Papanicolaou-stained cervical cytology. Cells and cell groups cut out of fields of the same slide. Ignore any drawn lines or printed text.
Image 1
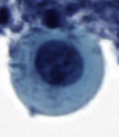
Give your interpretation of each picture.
Interpretation: parabasal cell(s).
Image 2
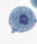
Seen here: parabasal cell(s) (category: normal cellular component).
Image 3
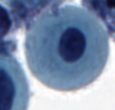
Read as parabasal cell(s).